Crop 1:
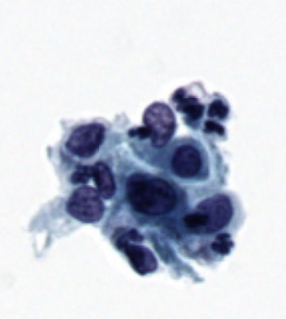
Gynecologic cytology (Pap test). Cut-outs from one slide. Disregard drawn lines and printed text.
This shows HSIL.
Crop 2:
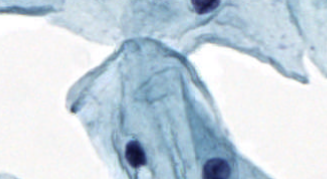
Intermediate squamous cell(s).
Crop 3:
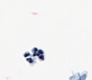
Read as neutrophil(s).
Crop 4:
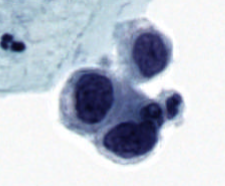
HSIL.
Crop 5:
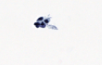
Neutrophil(s).
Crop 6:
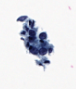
HSIL.
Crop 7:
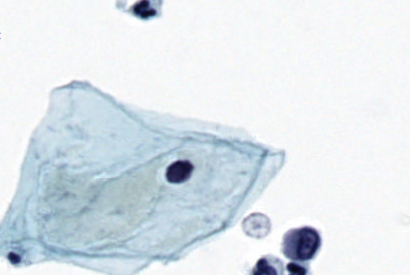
Interpretation: superficial squamous cell(s).
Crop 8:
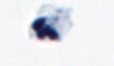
Read as neutrophil(s).